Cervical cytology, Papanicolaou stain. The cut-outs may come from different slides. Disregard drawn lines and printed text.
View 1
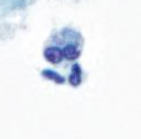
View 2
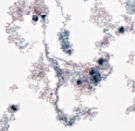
View 1: neutrophil(s)
View 2: Candida spp.